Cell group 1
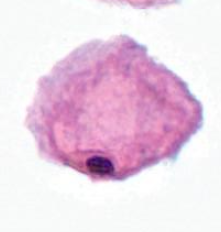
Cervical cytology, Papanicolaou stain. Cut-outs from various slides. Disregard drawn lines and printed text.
Read as superficial squamous cell(s).
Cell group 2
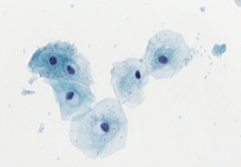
Seen here: superficial squamous cell(s) (category: normal cellular component).